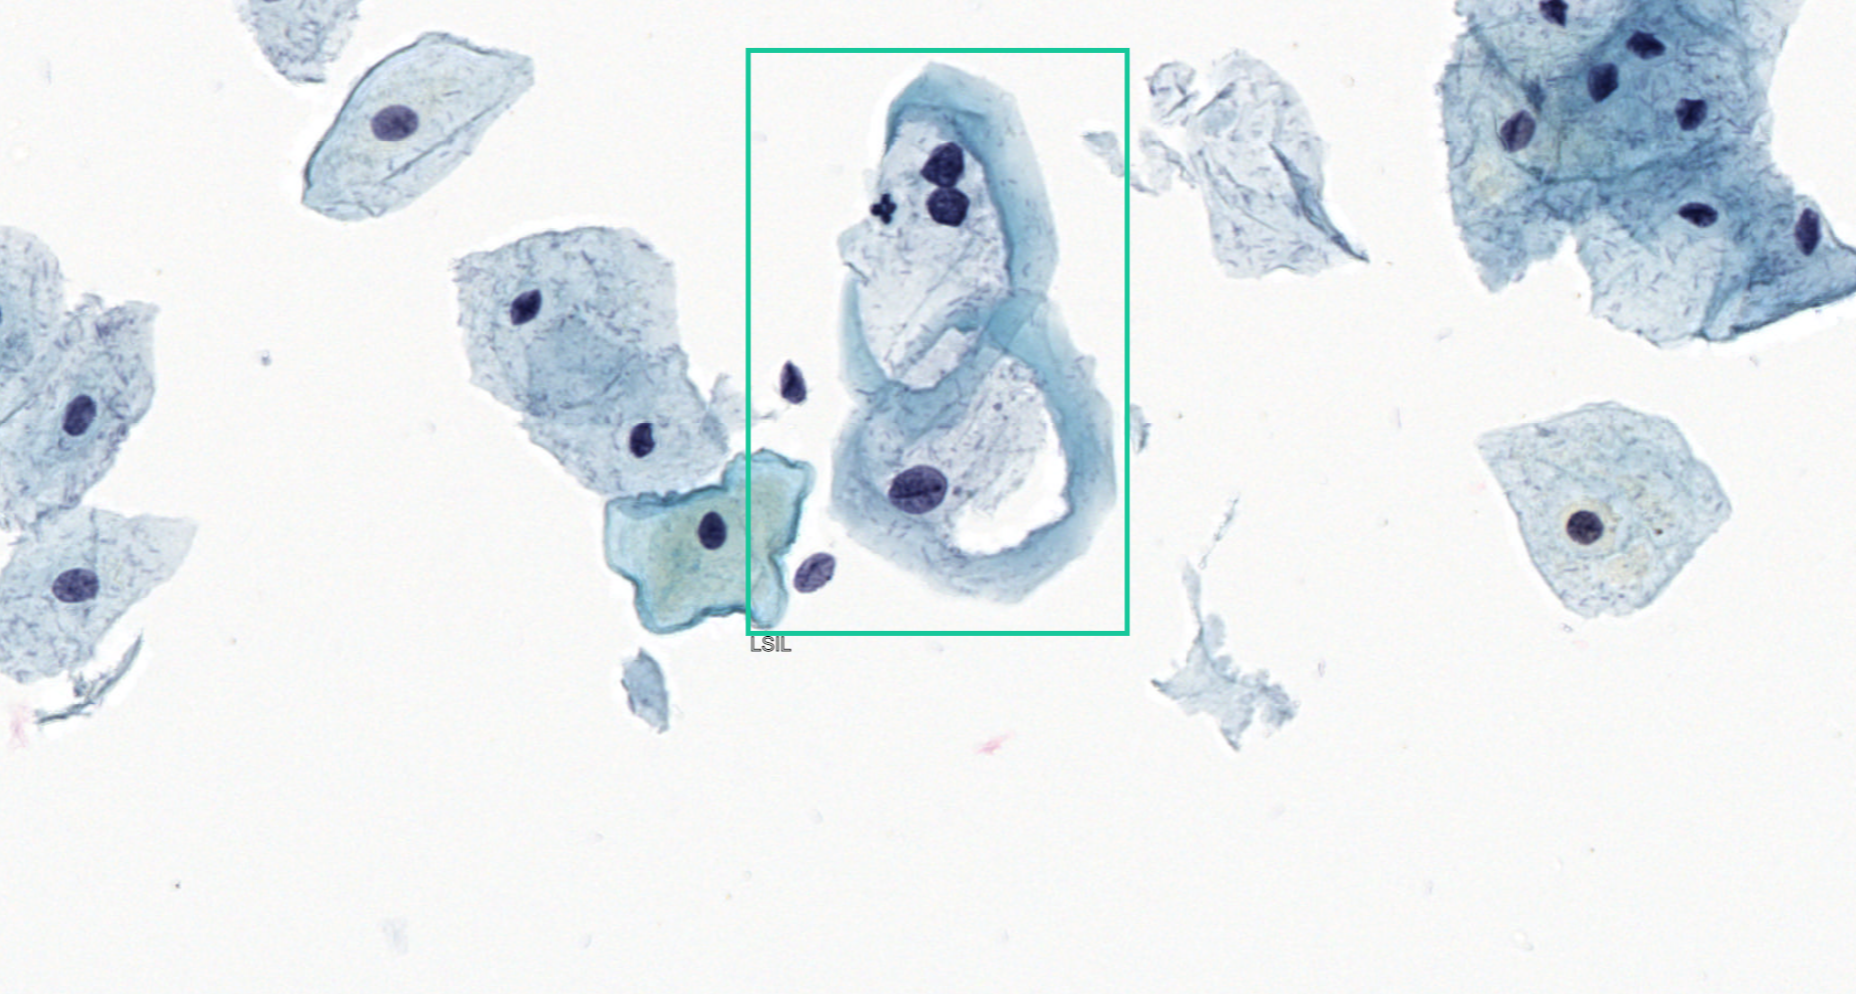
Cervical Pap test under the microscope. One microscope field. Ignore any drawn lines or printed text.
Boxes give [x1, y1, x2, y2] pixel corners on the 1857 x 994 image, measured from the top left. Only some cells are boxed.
Intermediate squamous cell(s) at [1421, 371, 1794, 644]
Superficial squamous cell(s) at [1447, 0, 1857, 353]